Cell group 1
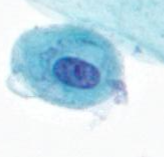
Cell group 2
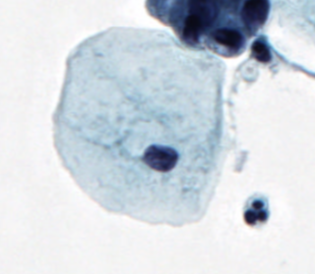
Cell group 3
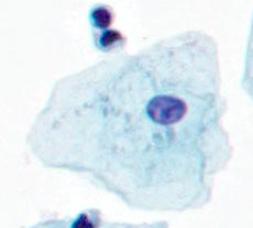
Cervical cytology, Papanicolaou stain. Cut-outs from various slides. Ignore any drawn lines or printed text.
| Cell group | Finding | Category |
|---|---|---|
| 1 | squamous metaplasia | non-neoplastic finding |
| 2 | intermediate squamous cell(s) | normal cellular component |
| 3 | intermediate squamous cell(s) | normal cellular component |